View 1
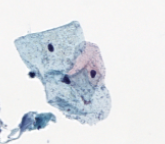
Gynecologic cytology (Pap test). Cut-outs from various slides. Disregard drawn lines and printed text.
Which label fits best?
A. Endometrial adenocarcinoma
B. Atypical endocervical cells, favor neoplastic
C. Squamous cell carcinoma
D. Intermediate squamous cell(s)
D. Intermediate squamous cell(s)
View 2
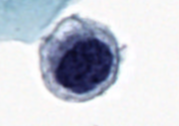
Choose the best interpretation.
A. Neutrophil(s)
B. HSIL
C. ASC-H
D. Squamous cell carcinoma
B. HSIL
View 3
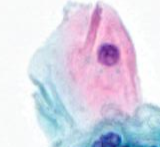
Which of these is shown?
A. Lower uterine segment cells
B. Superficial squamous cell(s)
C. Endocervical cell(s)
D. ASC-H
B. Superficial squamous cell(s)